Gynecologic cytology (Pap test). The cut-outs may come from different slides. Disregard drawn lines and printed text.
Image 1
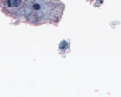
{"finding": "Trichomonas vaginalis", "category": "organism"}
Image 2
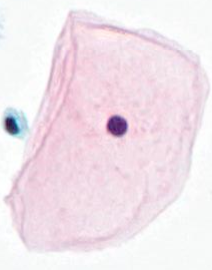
{"finding": "superficial squamous cell(s)", "category": "normal cellular component"}
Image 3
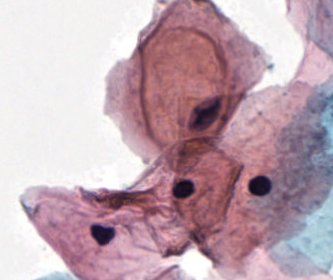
{"finding": "superficial squamous cell(s)", "category": "normal cellular component"}
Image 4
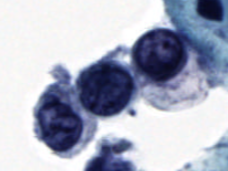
{"finding": "ASC-H", "category": "epithelial cell abnormality, squamous"}
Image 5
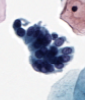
{"finding": "endocervical cell(s)", "category": "normal cellular component"}
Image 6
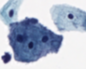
{"finding": "Gardnerella vaginalis", "category": "organism"}